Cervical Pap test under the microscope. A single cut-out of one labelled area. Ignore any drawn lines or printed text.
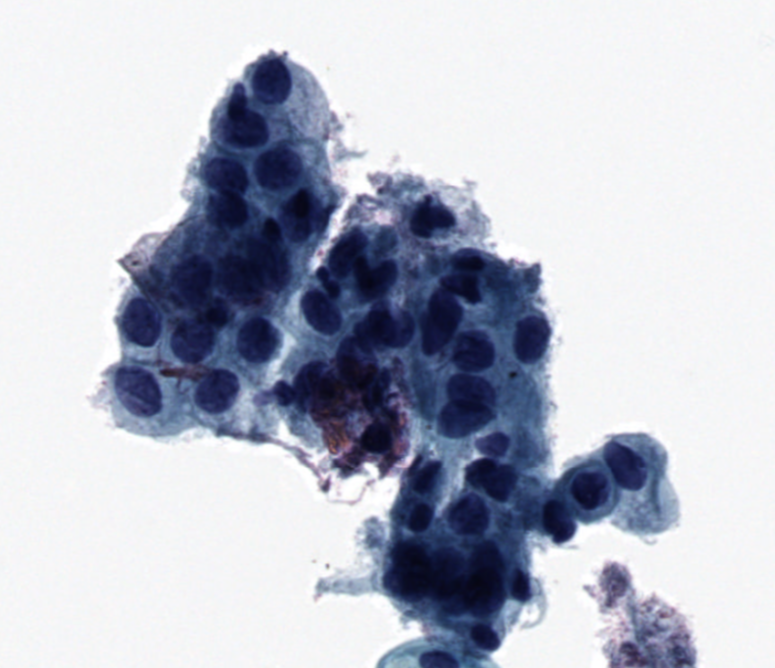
{"finding": "ASC-H", "category": "epithelial cell abnormality, squamous"}